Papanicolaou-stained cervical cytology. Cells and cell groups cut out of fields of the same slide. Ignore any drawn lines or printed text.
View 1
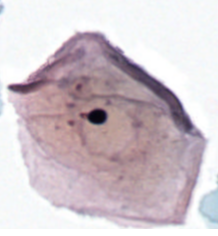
Read as superficial squamous cell(s).
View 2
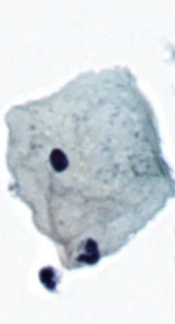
Superficial squamous cell(s).
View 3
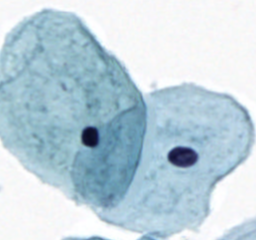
The finding here is superficial squamous cell(s).
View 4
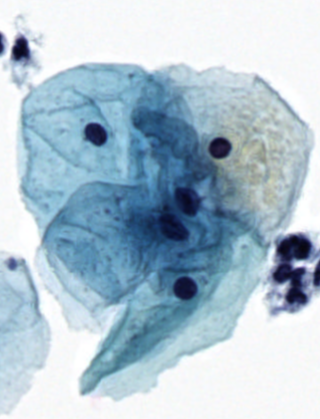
Superficial squamous cell(s).